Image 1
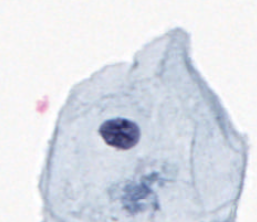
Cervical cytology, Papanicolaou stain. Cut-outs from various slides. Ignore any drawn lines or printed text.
Finding: intermediate squamous cell(s)
Category: normal cellular component
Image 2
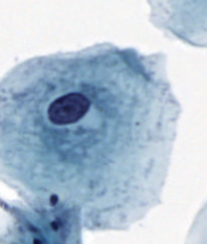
Finding: intermediate squamous cell(s)
Category: normal cellular component
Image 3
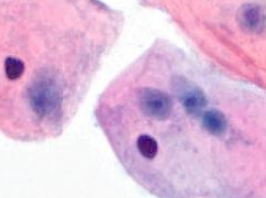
Finding: Trichomonas vaginalis
Category: organism
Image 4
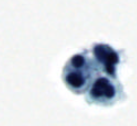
Finding: polymorphonuclear neutrophil(s)